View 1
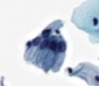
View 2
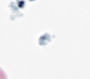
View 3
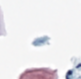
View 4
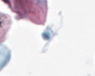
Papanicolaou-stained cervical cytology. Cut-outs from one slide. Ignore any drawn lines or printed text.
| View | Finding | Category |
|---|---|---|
| 1 | endocervical glandular cell(s) | normal cellular component |
| 2 | Trichomonas vaginalis | organism |
| 3 | Trichomonas vaginalis | organism |
| 4 | Trichomonas vaginalis | organism |